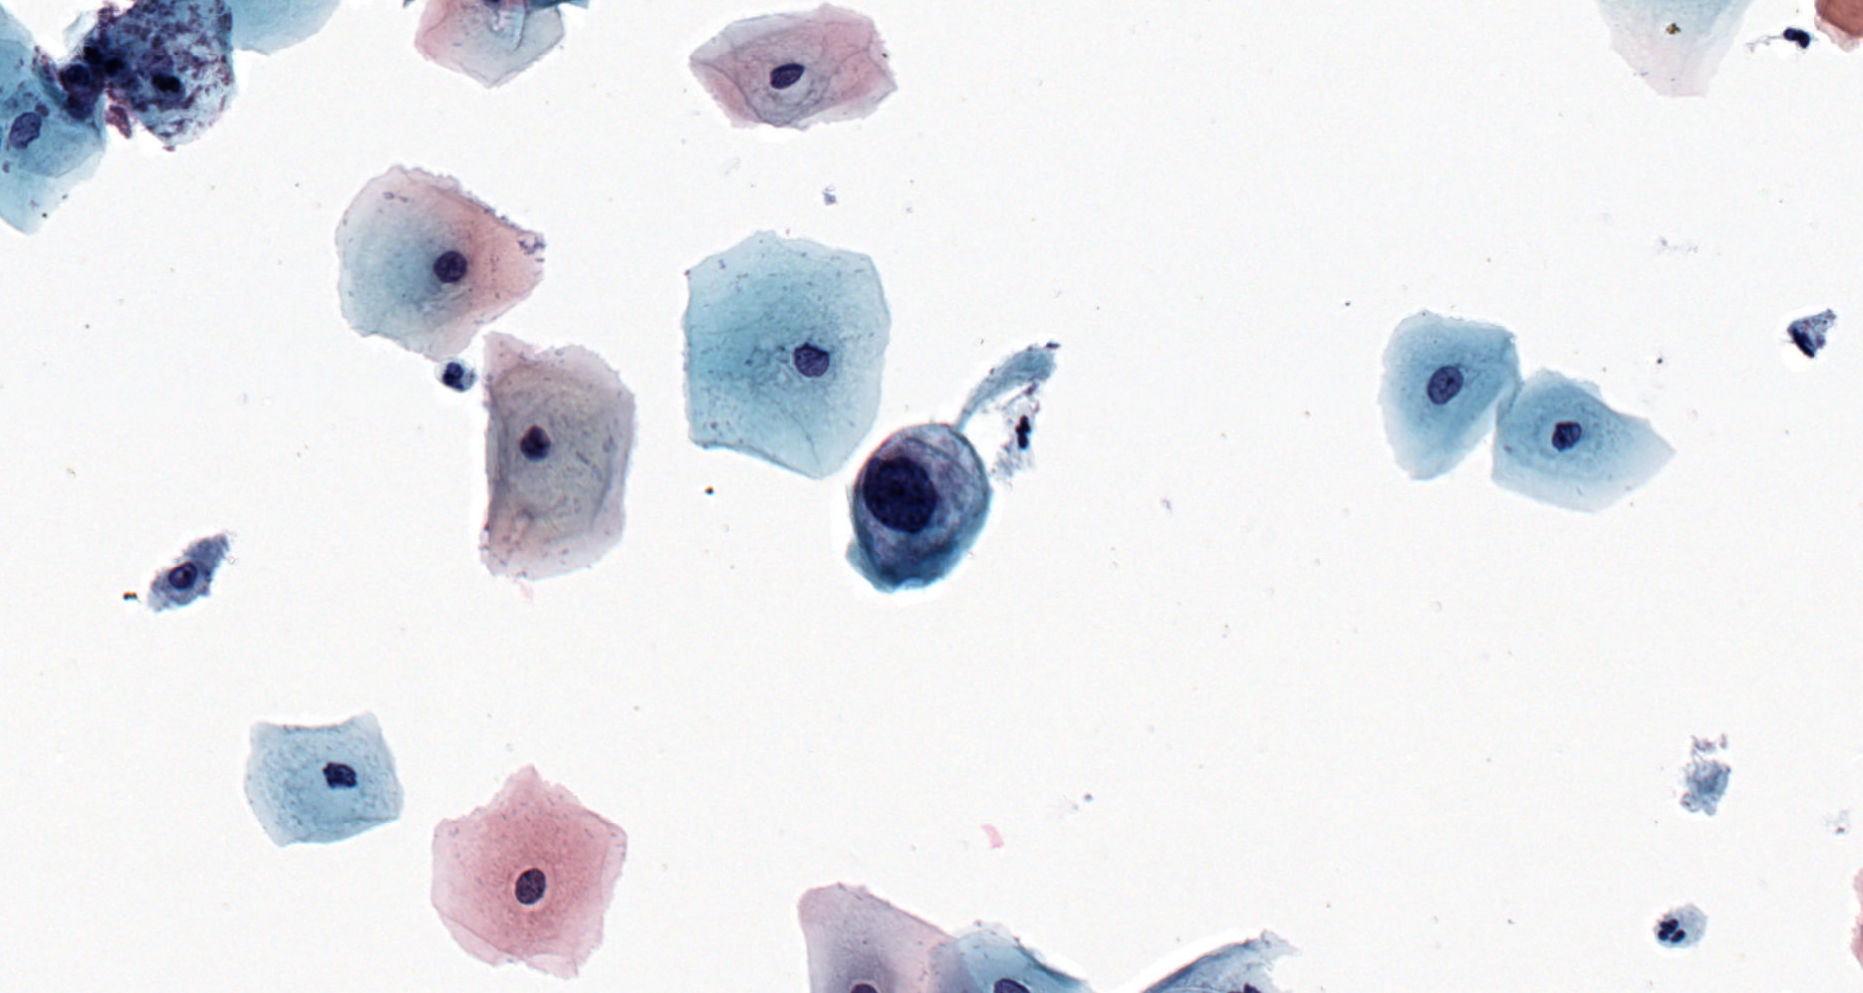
Pap test, light microscopy.
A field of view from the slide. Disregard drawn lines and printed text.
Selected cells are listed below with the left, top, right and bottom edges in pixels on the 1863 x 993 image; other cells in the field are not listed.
- left=207, top=678, right=422, bottom=870: superficial squamous cell(s)
- left=302, top=150, right=569, bottom=375: superficial squamous cell(s)
- left=421, top=304, right=662, bottom=605: superficial squamous cell(s)
- left=652, top=0, right=968, bottom=171: superficial squamous cell(s)